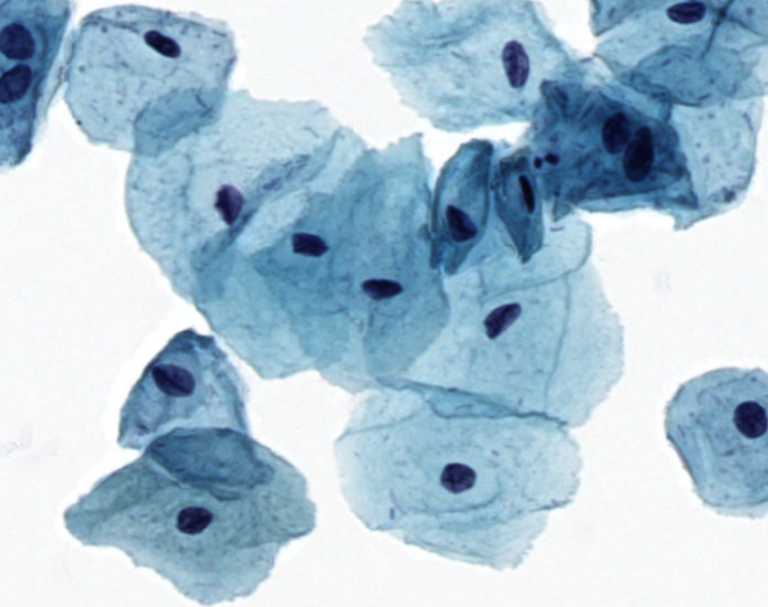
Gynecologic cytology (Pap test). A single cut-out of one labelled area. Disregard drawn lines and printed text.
{"finding": "intermediate squamous cell(s)", "category": "normal cellular component"}